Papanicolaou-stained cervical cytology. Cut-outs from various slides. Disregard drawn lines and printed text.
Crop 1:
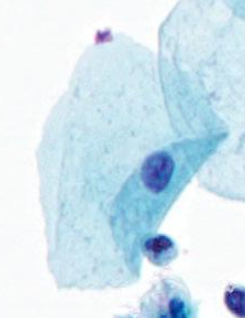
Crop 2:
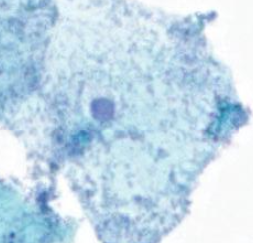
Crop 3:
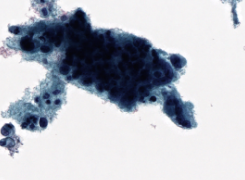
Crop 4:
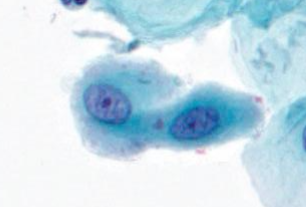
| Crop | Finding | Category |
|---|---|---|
| 1 | intermediate squamous cell(s) | normal cellular component |
| 2 | Gardnerella vaginalis (shift in flora suggestive of bacterial vaginosis) | organism |
| 3 | atypical glandular cells, favor neoplastic | epithelial cell abnormality, glandular |
| 4 | squamous metaplasia | non-neoplastic finding |